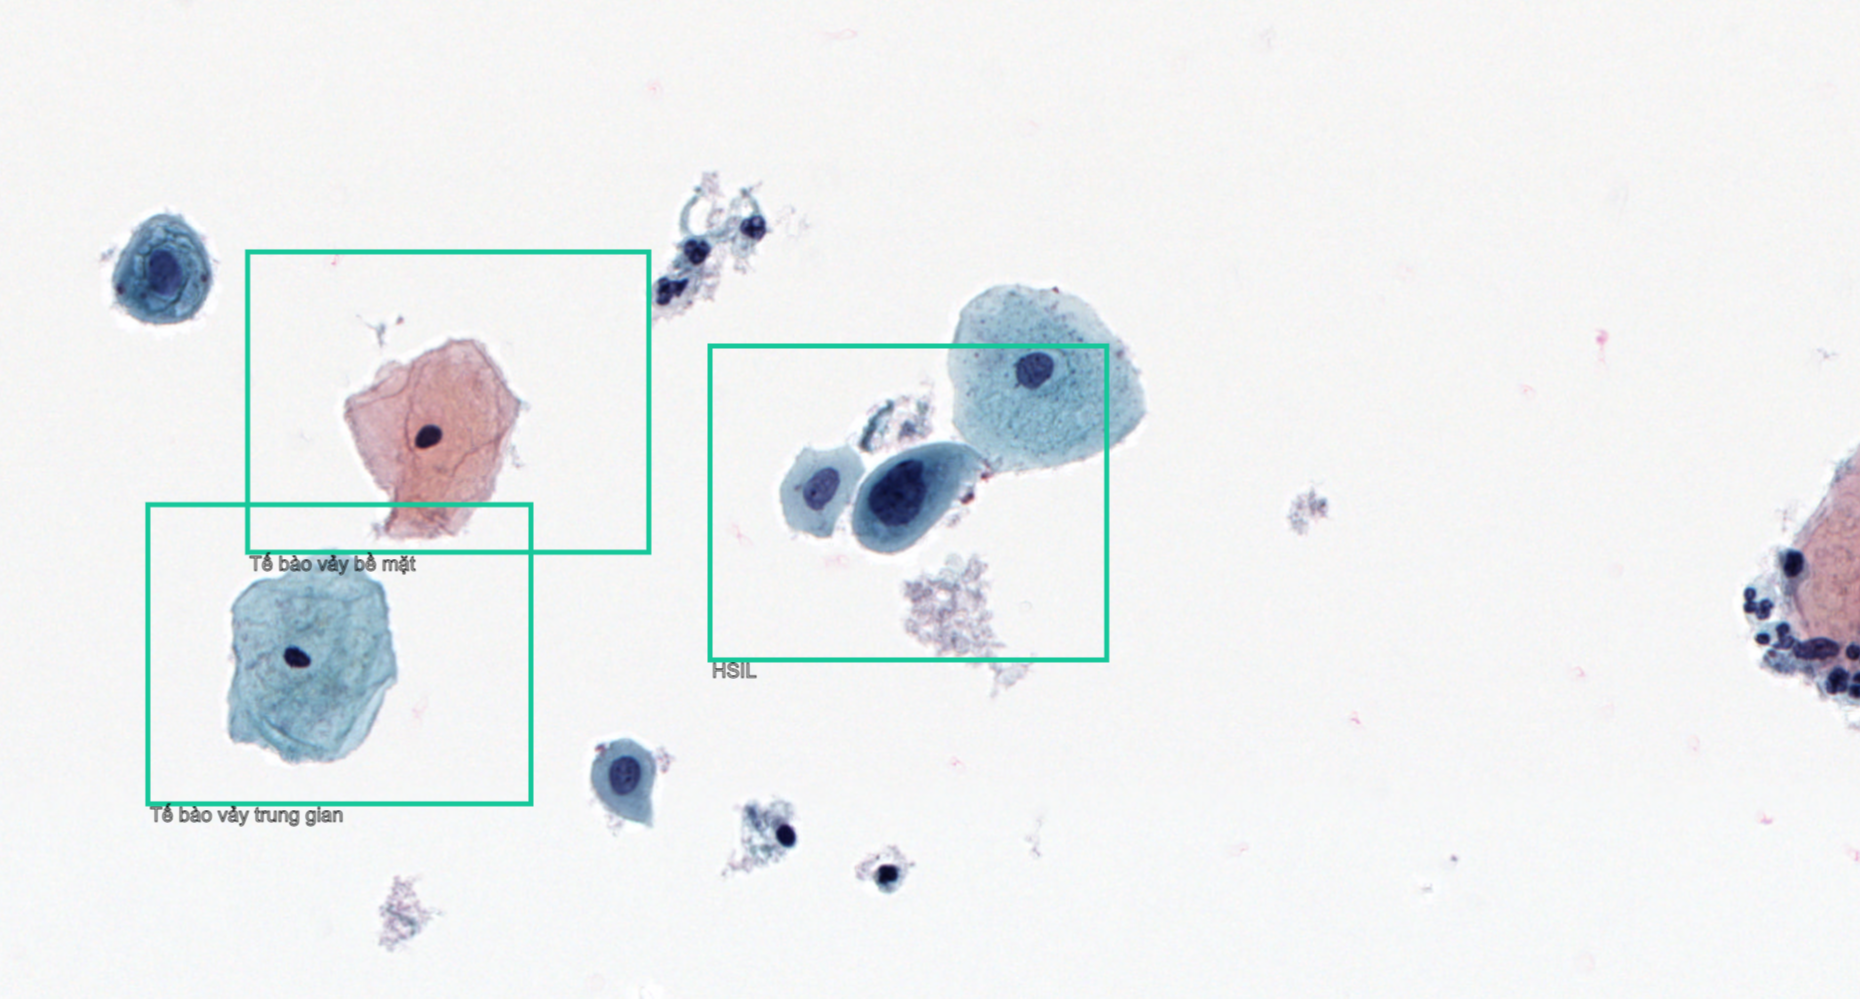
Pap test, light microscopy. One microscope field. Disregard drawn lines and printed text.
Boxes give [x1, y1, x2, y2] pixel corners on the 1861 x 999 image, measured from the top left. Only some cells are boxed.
- [248, 252, 649, 553]: superficial squamous cell(s)
- [543, 684, 882, 870]: parabasal cell(s)
- [711, 346, 1107, 660]: HSIL